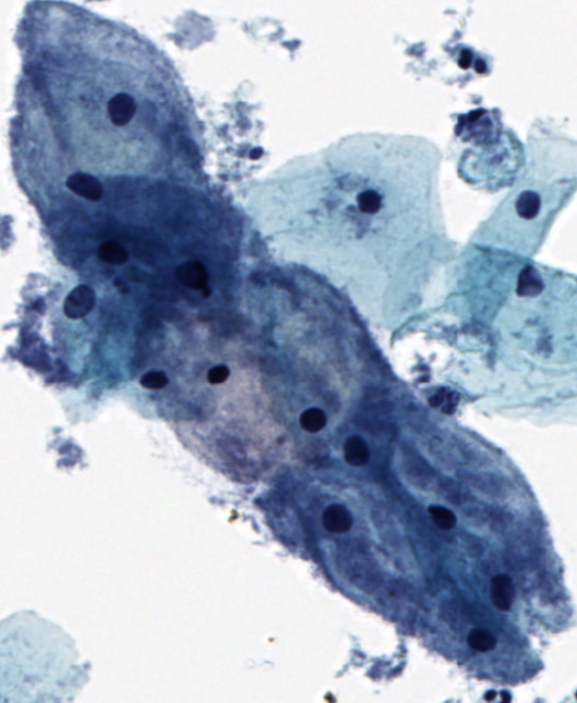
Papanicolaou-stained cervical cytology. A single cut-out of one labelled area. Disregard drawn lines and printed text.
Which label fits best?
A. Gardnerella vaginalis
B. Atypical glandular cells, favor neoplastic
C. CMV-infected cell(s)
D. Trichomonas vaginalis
A. Gardnerella vaginalis